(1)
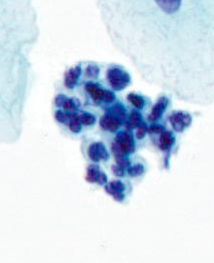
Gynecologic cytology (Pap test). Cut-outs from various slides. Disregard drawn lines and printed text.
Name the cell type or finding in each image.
Interpretation: neutrophil(s).
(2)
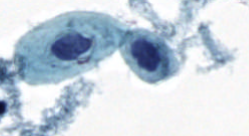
Interpretation: squamous metaplasia.
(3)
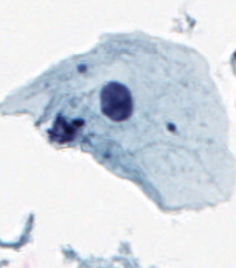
Interpretation: intermediate squamous cell(s).
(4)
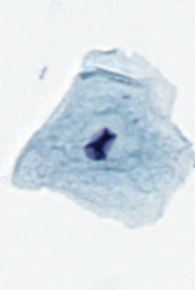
Superficial squamous cell(s). Category: normal cellular component.
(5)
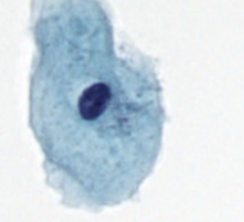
Seen here: intermediate squamous cell(s) (category: normal cellular component).